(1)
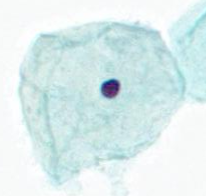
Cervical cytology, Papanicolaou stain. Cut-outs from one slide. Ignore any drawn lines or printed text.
Superficial squamous cell(s). Category: normal cellular component.
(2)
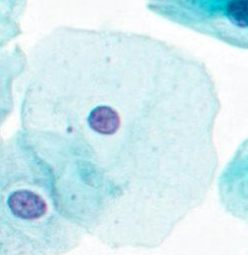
Seen here: intermediate squamous cell(s) (category: normal cellular component).
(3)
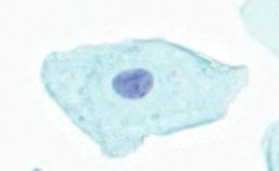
The finding here is intermediate squamous cell(s).